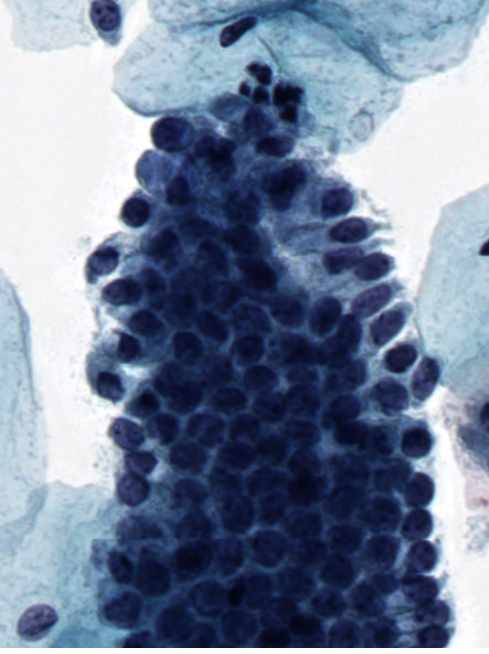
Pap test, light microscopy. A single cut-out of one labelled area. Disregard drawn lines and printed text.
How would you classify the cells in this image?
Read as endocervical glandular cell(s).